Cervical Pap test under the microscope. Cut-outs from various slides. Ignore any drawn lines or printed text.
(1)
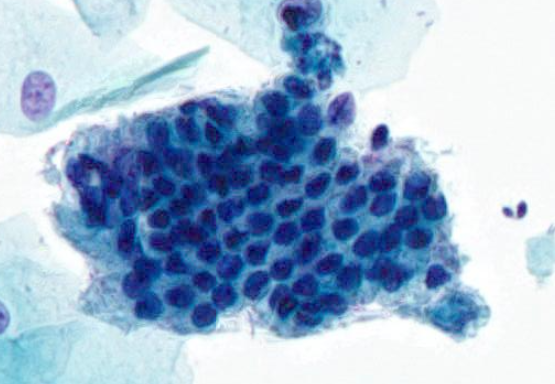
This shows endocervical glandular cell(s).
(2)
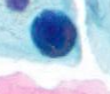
Atypical squamous cells of undetermined significance (ASC-US).
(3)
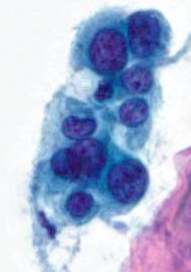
This shows ASC-H.
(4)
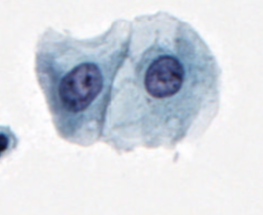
Squamous metaplasia.
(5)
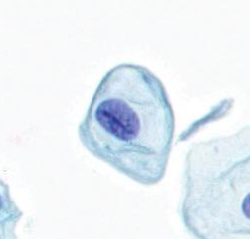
LSIL. Category: epithelial cell abnormality, squamous.
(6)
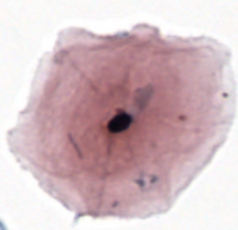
Read as superficial squamous cell(s).
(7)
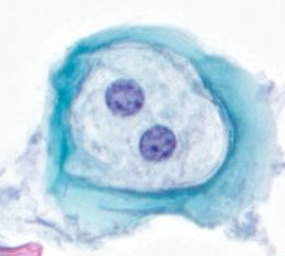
LSIL.
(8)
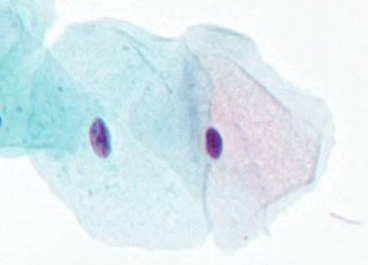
Interpretation: superficial squamous cell(s).